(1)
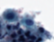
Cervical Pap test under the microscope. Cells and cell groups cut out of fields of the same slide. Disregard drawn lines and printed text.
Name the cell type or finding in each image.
The finding here is squamous metaplasia.
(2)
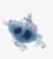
Interpretation: basal cell(s).
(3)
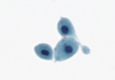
Parabasal cell(s). Category: normal cellular component.
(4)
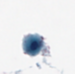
Read as parabasal cell(s).
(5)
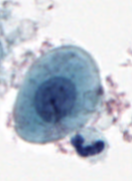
Interpretation: parabasal cell(s).